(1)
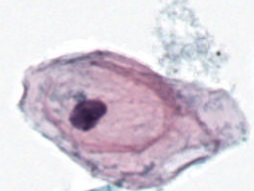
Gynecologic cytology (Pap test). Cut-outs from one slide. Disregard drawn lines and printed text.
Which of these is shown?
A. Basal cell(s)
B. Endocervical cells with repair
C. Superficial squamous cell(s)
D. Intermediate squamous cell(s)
C. Superficial squamous cell(s)
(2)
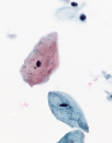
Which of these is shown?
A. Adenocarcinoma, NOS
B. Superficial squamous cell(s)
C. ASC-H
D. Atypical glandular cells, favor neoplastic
B. Superficial squamous cell(s)